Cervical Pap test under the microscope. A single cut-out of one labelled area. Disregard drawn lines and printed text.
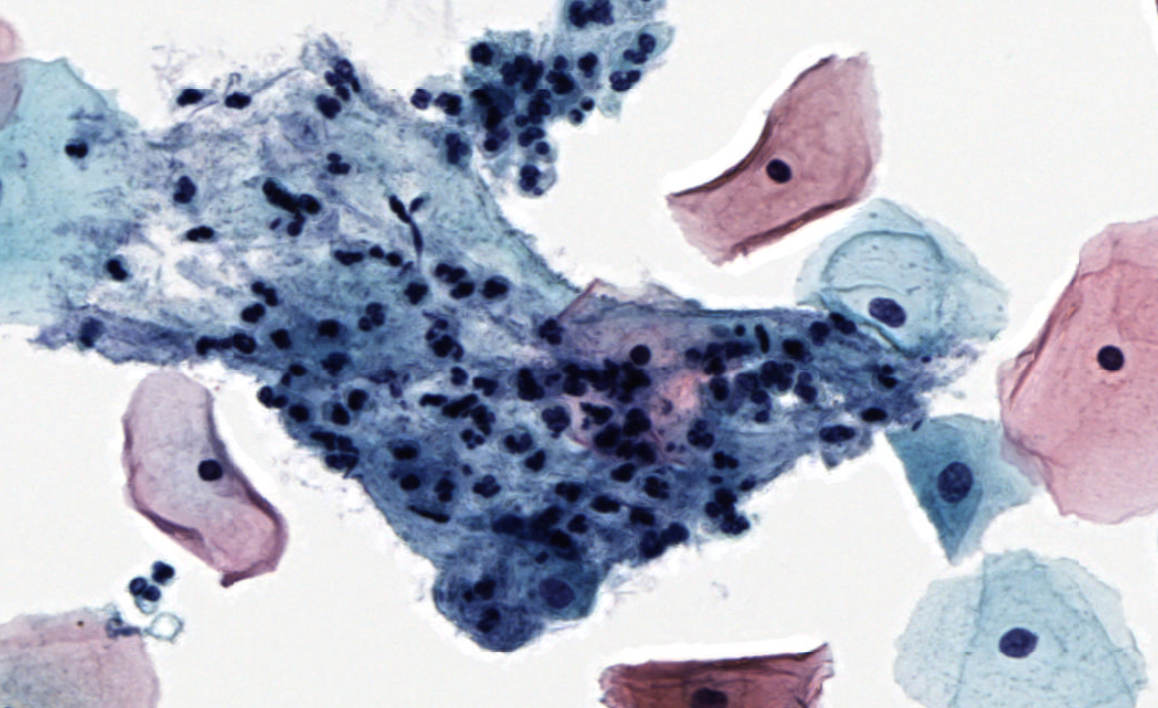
Finding: polymorphonuclear neutrophil(s)